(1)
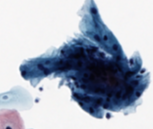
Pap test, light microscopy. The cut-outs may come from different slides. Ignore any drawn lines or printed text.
Finding: intermediate squamous cell(s)
Category: normal cellular component
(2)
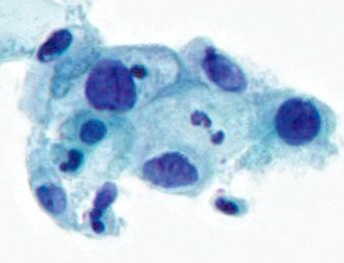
Finding: atypical glandular cells, favor neoplastic (AGC-FN)
Category: epithelial cell abnormality, glandular
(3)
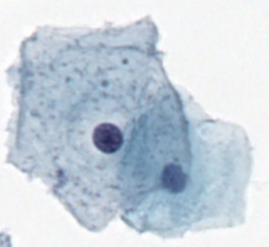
Finding: intermediate squamous cell(s)
Category: normal cellular component